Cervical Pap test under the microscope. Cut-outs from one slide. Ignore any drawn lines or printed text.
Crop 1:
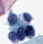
Endocervical cell(s). Category: normal cellular component.
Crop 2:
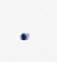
The finding here is polymorphonuclear neutrophil(s).
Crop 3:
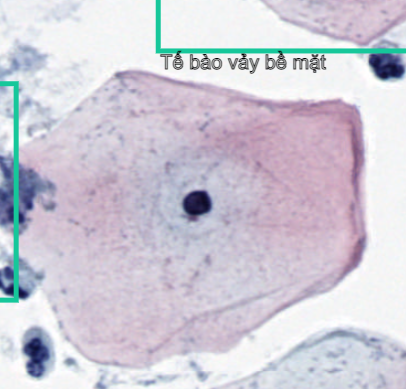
Superficial squamous cell(s).
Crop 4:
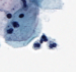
Read as polymorphonuclear neutrophil(s).
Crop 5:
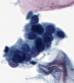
Endocervical cell(s). Category: normal cellular component.
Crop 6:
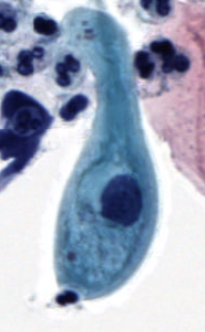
The finding here is squamous metaplasia.